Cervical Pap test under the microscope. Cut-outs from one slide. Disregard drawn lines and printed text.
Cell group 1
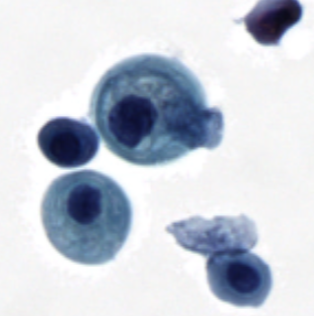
Parabasal cell(s). Category: normal cellular component.
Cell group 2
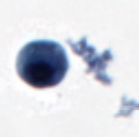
Read as parabasal cell(s).
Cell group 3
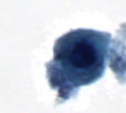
Seen here: parabasal cell(s) (category: normal cellular component).
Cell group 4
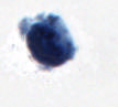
Read as basal cell(s).
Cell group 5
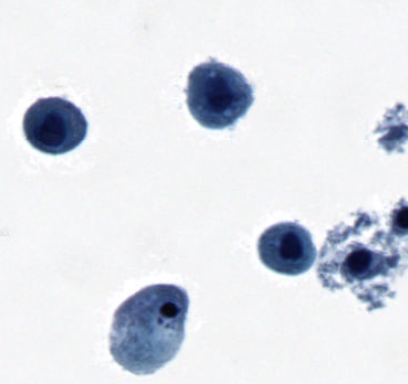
Read as parabasal cell(s).